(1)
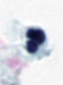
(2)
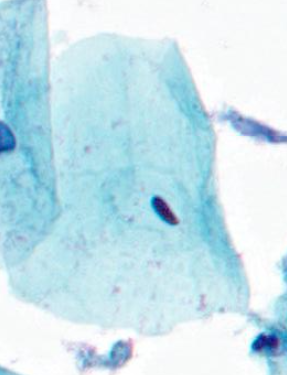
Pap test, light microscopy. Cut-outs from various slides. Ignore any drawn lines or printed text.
Image 1: polymorphonuclear neutrophil(s)
Image 2: superficial squamous cell(s)